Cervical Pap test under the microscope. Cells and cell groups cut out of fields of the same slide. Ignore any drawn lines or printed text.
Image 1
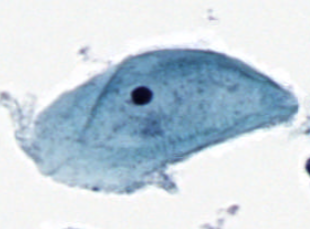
This shows superficial squamous cell(s).
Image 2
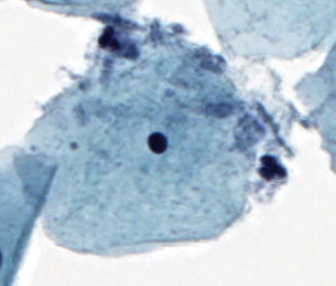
Interpretation: superficial squamous cell(s).
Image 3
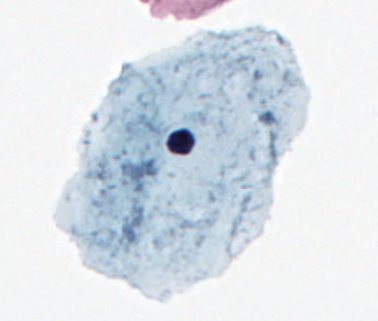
The finding here is superficial squamous cell(s).
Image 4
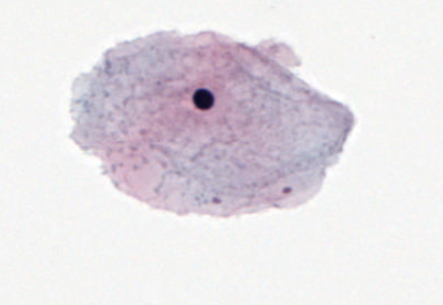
Read as superficial squamous cell(s).
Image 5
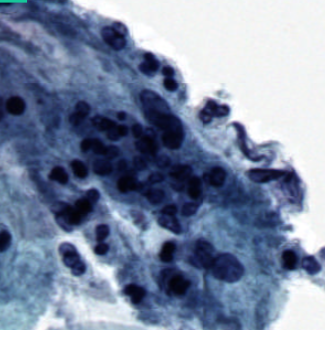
Interpretation: polymorphonuclear neutrophil(s).
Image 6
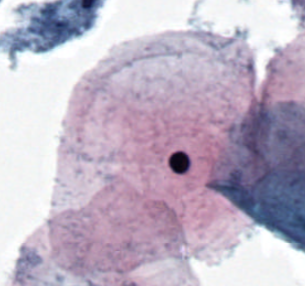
Read as superficial squamous cell(s).